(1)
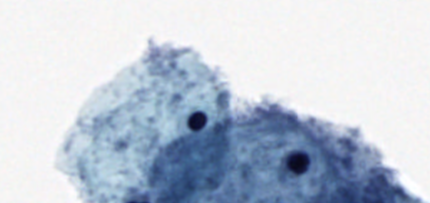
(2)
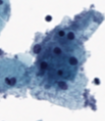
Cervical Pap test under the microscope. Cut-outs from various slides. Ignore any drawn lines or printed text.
Image 1: Gardnerella vaginalis (shift in flora suggestive of bacterial vaginosis)
Image 2: Gardnerella vaginalis (shift in flora suggestive of bacterial vaginosis)